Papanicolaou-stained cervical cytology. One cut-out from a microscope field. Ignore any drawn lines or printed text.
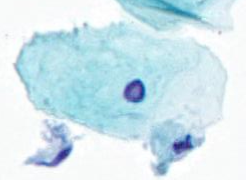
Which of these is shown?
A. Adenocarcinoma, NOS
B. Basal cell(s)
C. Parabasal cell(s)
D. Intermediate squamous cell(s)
D. Intermediate squamous cell(s)